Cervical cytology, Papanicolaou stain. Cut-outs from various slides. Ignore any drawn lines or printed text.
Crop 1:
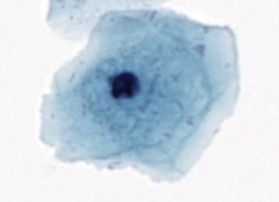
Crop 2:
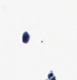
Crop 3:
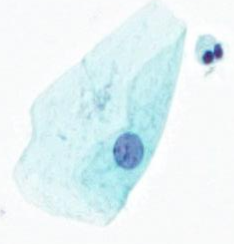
Crop 1: superficial squamous cell(s)
Crop 2: neutrophil(s)
Crop 3: intermediate squamous cell(s)